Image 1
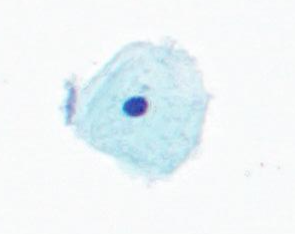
Gynecologic cytology (Pap test).
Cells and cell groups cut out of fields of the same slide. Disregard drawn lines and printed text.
This shows intermediate squamous cell(s).
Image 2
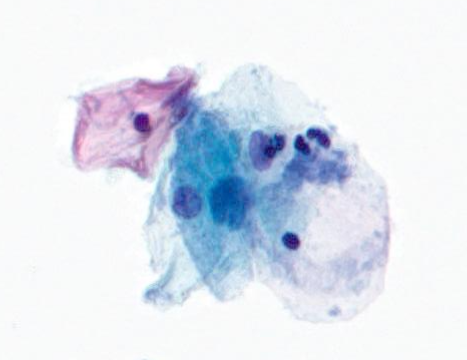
Superficial squamous cell(s).
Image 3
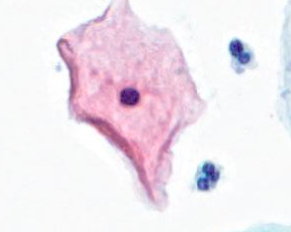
Superficial squamous cell(s). Category: normal cellular component.
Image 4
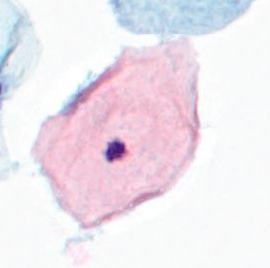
Superficial squamous cell(s). Category: normal cellular component.
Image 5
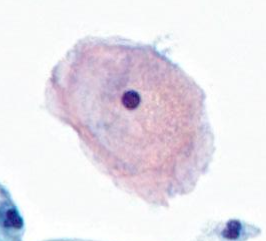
The finding here is superficial squamous cell(s).